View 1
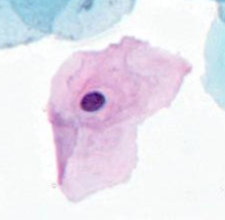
Papanicolaou-stained cervical cytology.
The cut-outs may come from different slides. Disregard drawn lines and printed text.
{"finding": "superficial squamous cell(s)", "category": "normal cellular component"}
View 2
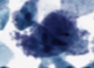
{"finding": "Gardnerella vaginalis", "category": "organism"}
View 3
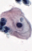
{"finding": "superficial squamous cell(s)", "category": "normal cellular component"}
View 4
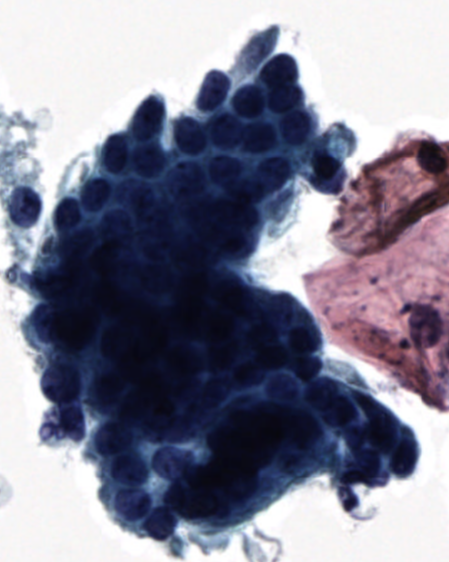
{"finding": "endocervical cell(s)", "category": "normal cellular component"}
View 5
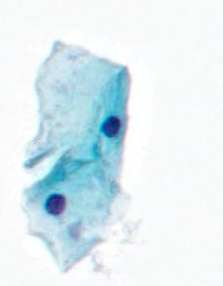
{"finding": "intermediate squamous cell(s)", "category": "normal cellular component"}
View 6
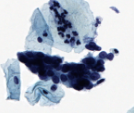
{"finding": "ASC-H", "category": "epithelial cell abnormality, squamous"}
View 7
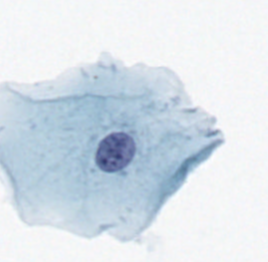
{"finding": "intermediate squamous cell(s)", "category": "normal cellular component"}
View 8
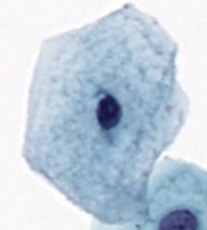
{"finding": "superficial squamous cell(s)", "category": "normal cellular component"}